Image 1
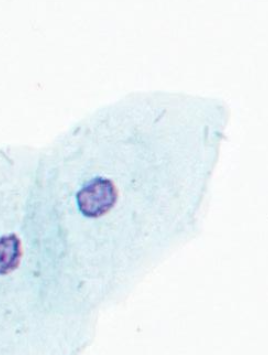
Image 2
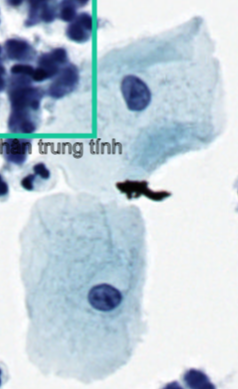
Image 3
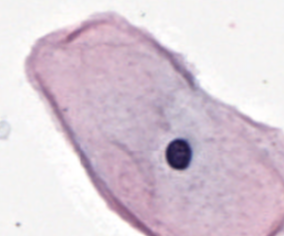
Papanicolaou-stained cervical cytology.
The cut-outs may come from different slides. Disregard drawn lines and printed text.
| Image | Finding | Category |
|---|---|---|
| 1 | superficial squamous cell(s) | normal cellular component |
| 2 | intermediate squamous cell(s) | normal cellular component |
| 3 | superficial squamous cell(s) | normal cellular component |